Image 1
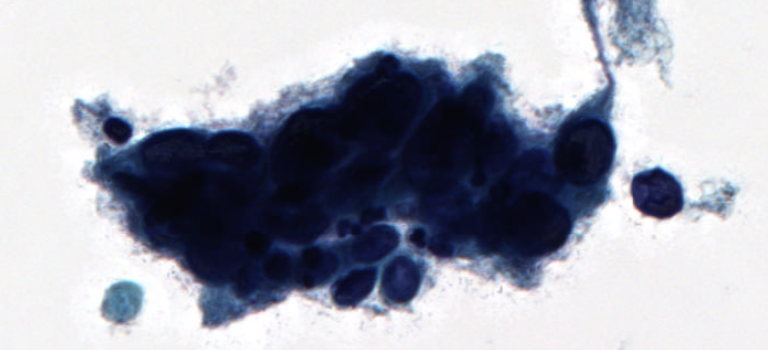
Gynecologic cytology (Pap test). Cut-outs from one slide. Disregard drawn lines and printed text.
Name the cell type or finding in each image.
Read as atypical squamous cells, cannot exclude HSIL (ASC-H).
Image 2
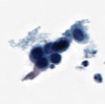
The finding here is atypical squamous cells, cannot exclude HSIL (ASC-H).
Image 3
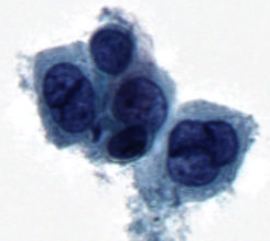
Seen here: atypical squamous cells, cannot exclude HSIL (ASC-H) (category: epithelial cell abnormality, squamous).
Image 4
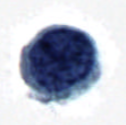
Interpretation: atypical squamous cells, cannot exclude HSIL (ASC-H).